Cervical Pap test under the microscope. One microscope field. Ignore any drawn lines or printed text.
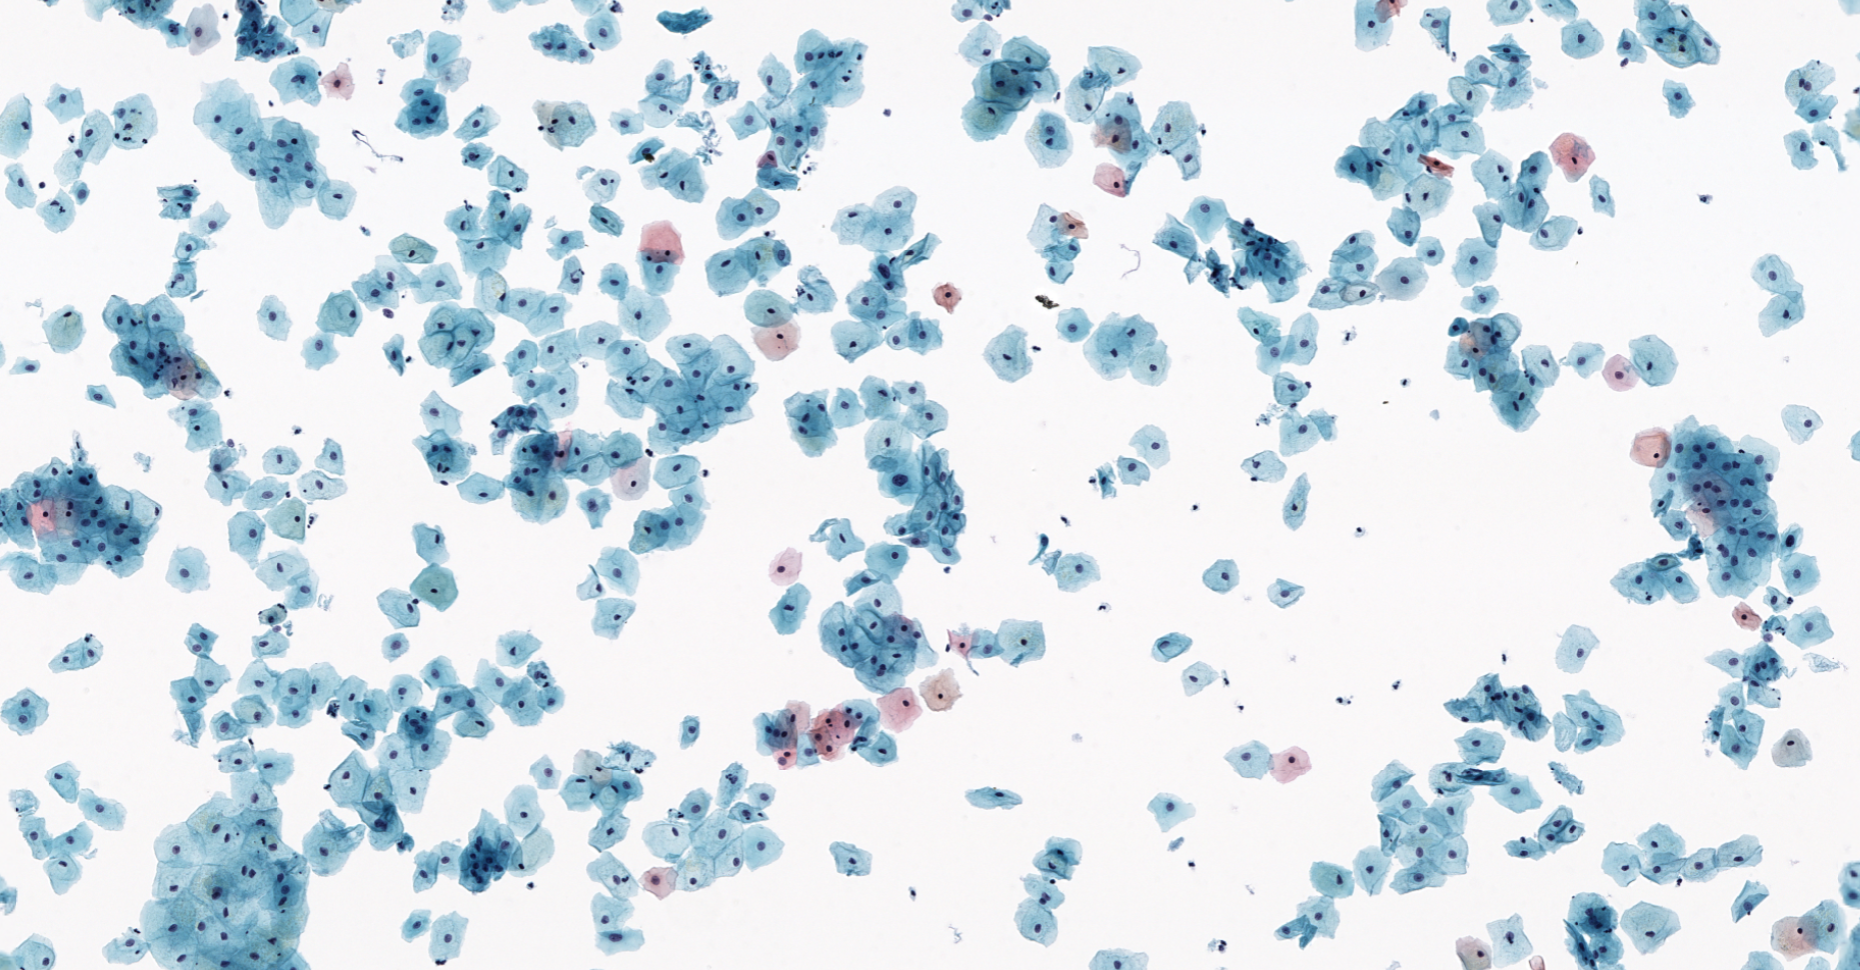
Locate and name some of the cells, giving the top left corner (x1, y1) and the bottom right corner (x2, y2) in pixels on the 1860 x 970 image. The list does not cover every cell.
1. Squamous metaplasia: x1=1017, y1=520, x2=1066, y2=567